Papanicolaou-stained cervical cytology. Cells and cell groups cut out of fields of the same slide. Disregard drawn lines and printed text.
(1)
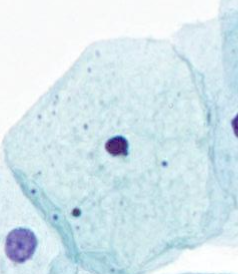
Finding: superficial squamous cell(s)
Category: normal cellular component
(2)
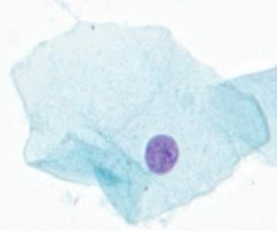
Finding: intermediate squamous cell(s)
Category: normal cellular component
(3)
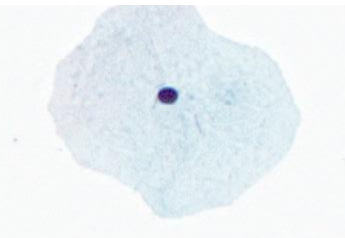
Finding: superficial squamous cell(s)
Category: normal cellular component
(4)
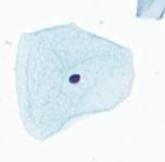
Finding: superficial squamous cell(s)
Category: normal cellular component
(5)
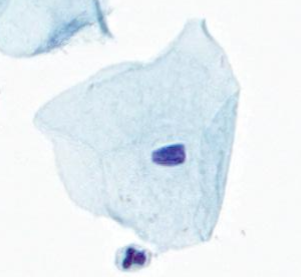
Finding: intermediate squamous cell(s)
Category: normal cellular component
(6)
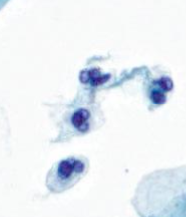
Finding: neutrophil(s)